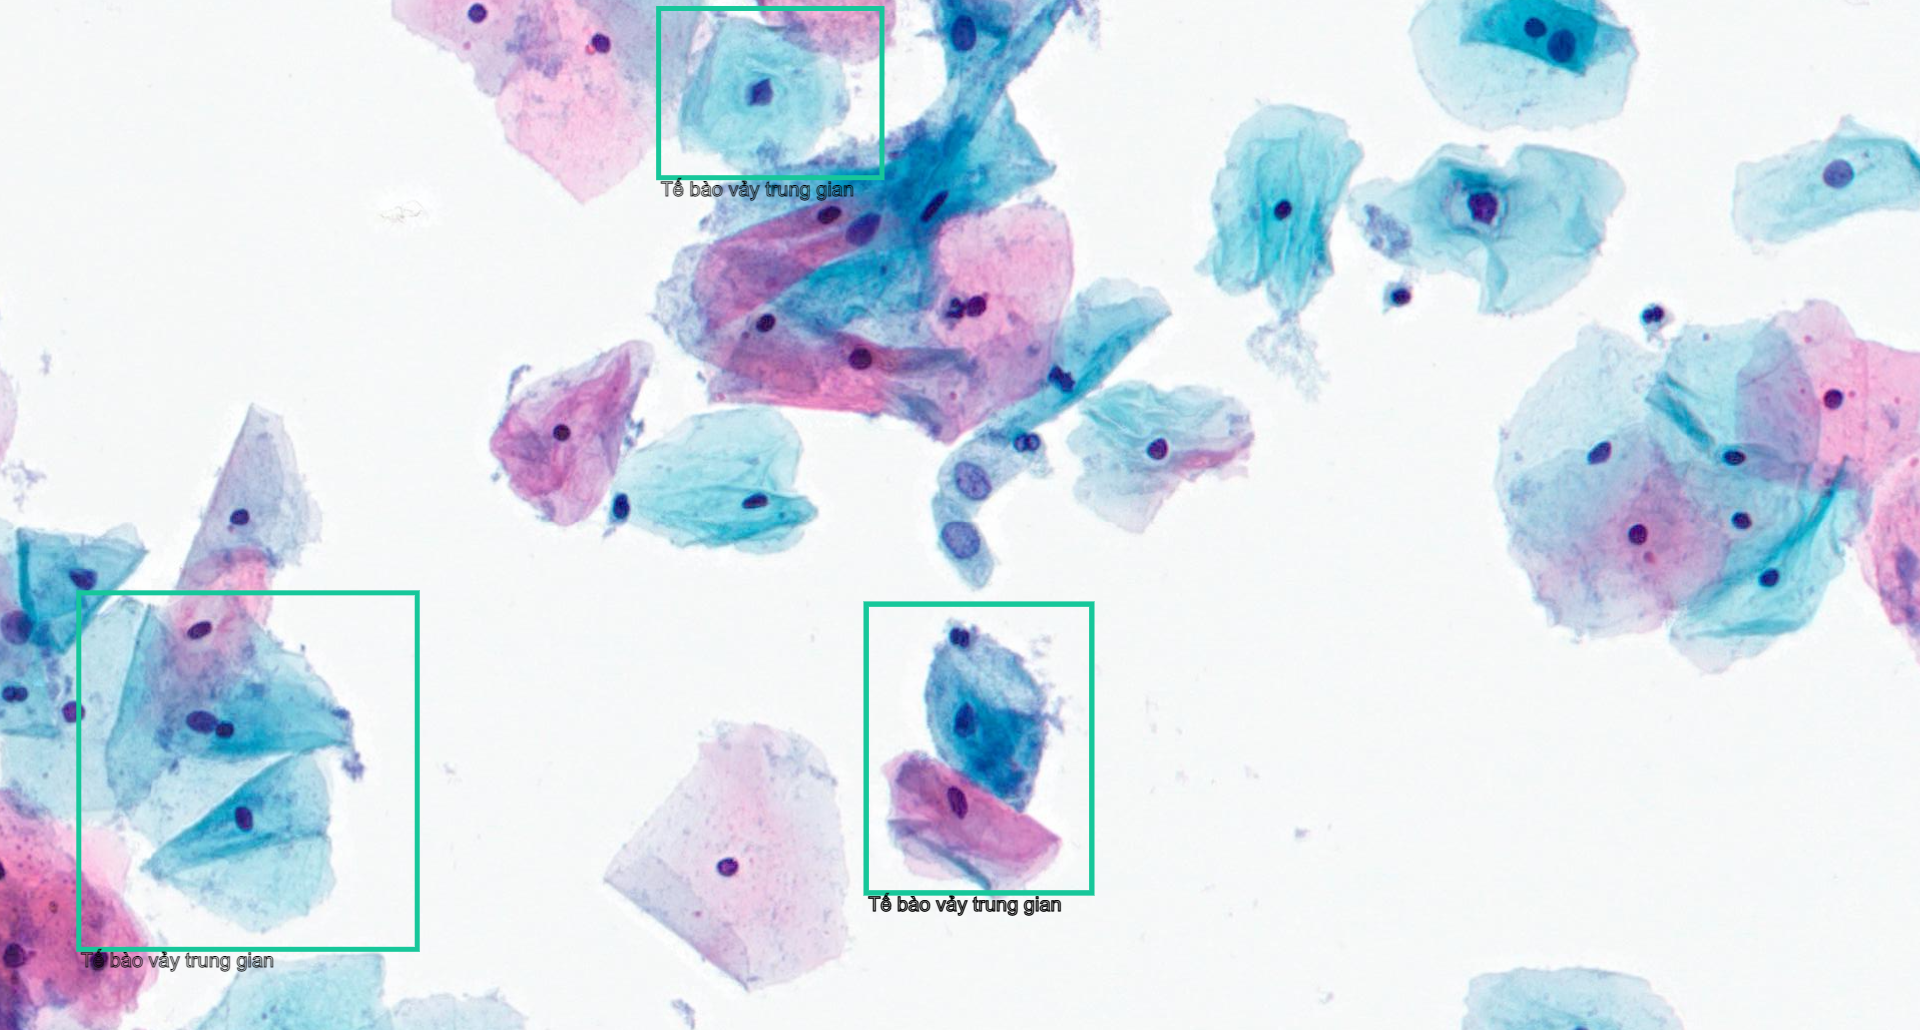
Pap test, light microscopy.
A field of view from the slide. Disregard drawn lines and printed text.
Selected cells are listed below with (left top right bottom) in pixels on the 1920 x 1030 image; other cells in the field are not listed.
Superficial squamous cell(s) at (79 593 417 949)
Superficial squamous cell(s) at (467 331 837 575)
Superficial squamous cell(s) at (582 719 886 1010)
Superficial squamous cell(s) at (659 8 882 178)
Superficial squamous cell(s) at (866 604 1092 893)
Superficial squamous cell(s) at (1191 92 1376 327)